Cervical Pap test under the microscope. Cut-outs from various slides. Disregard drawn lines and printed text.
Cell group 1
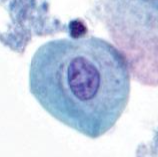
Seen here: parabasal cell(s) (category: normal cellular component).
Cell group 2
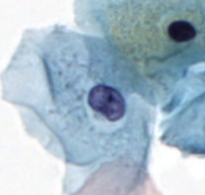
Interpretation: intermediate squamous cell(s).
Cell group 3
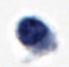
Interpretation: lymphocyte(s).
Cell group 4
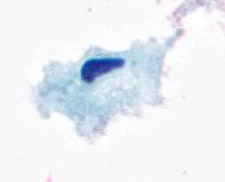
LSIL. Category: epithelial cell abnormality, squamous.
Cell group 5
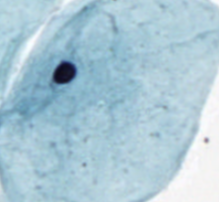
The finding here is superficial squamous cell(s).
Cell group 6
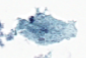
Seen here: Gardnerella vaginalis (category: organism).